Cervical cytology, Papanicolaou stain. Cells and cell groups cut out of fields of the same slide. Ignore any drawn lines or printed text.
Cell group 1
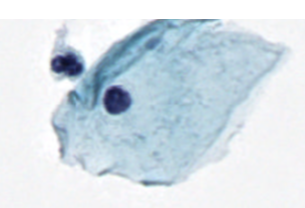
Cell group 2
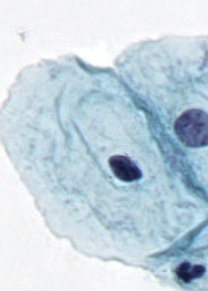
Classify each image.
Cell group 1: superficial squamous cell(s)
Cell group 2: superficial squamous cell(s)